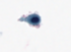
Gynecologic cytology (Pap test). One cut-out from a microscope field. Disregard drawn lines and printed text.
Seen here: basal cell(s) (category: normal cellular component).